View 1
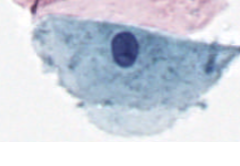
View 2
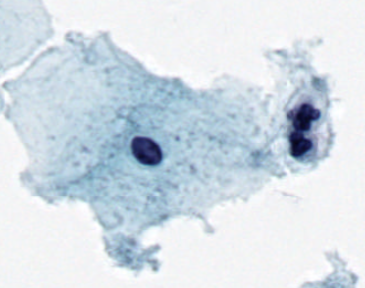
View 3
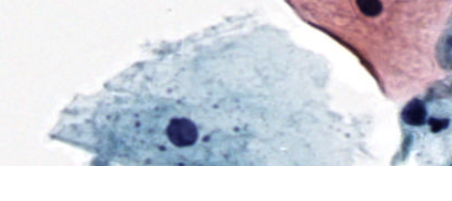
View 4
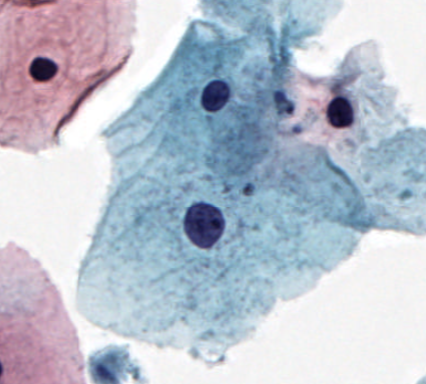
Papanicolaou-stained cervical cytology.
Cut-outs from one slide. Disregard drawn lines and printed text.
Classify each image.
View 1: intermediate squamous cell(s)
View 2: intermediate squamous cell(s)
View 3: Gardnerella vaginalis (shift in flora suggestive of bacterial vaginosis)
View 4: intermediate squamous cell(s)